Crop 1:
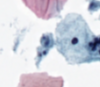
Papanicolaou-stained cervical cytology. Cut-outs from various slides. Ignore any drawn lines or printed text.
Read as Trichomonas vaginalis.
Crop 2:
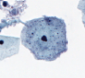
Interpretation: shift in flora suggestive of bacterial vaginosis.
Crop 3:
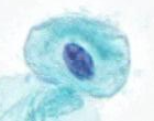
Seen here: squamous metaplasia (category: non-neoplastic finding).
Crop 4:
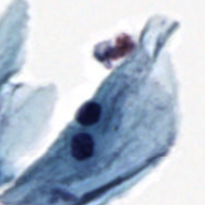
Interpretation: superficial squamous cell(s).
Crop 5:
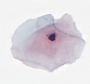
Interpretation: superficial squamous cell(s).
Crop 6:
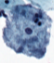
This shows shift in flora suggestive of bacterial vaginosis.